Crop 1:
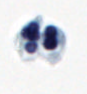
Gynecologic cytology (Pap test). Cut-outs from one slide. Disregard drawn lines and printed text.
{"finding": "neutrophil(s)"}
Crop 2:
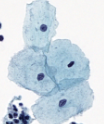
{"finding": "superficial squamous cell(s)", "category": "normal cellular component"}
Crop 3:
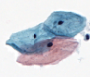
{"finding": "superficial squamous cell(s)", "category": "normal cellular component"}
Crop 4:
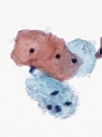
{"finding": "superficial squamous cell(s)", "category": "normal cellular component"}
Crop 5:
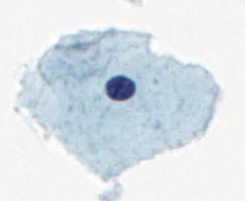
{"finding": "intermediate squamous cell(s)", "category": "normal cellular component"}
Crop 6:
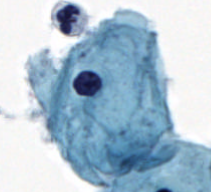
{"finding": "intermediate squamous cell(s)", "category": "normal cellular component"}